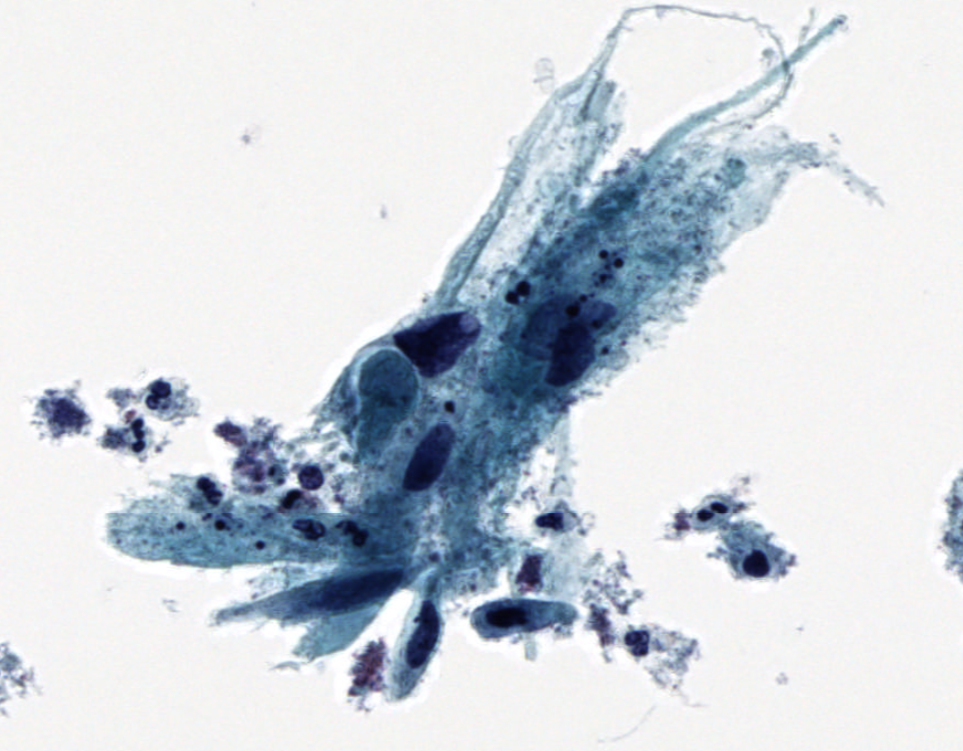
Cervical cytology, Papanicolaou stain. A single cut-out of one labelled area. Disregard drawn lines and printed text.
Seen here: squamous cell carcinoma (SCC) (category: epithelial cell abnormality, squamous).